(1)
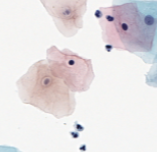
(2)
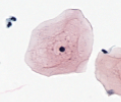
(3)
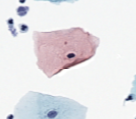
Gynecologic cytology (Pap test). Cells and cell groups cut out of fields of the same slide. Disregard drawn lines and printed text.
Image 1: superficial squamous cell(s)
Image 2: superficial squamous cell(s)
Image 3: superficial squamous cell(s)